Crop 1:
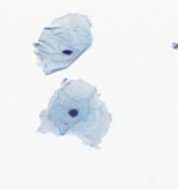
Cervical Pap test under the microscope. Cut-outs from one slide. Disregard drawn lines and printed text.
Seen here: superficial squamous cell(s) (category: normal cellular component).
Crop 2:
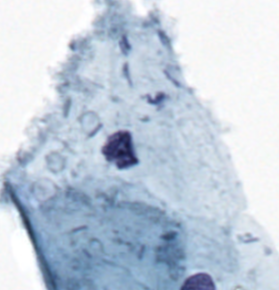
Interpretation: intermediate squamous cell(s).
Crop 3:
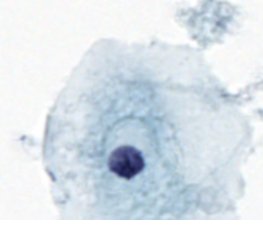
Seen here: intermediate squamous cell(s) (category: normal cellular component).
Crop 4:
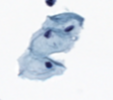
This shows superficial squamous cell(s).